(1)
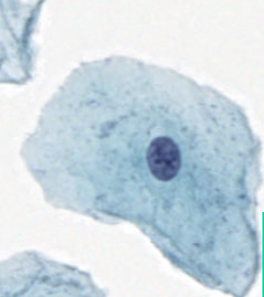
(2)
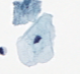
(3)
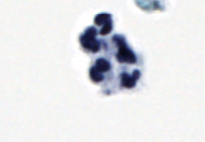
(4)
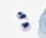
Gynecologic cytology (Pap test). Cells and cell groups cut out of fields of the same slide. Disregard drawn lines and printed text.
Image 1: intermediate squamous cell(s)
Image 2: intermediate squamous cell(s)
Image 3: polymorphonuclear neutrophil(s)
Image 4: polymorphonuclear neutrophil(s)